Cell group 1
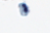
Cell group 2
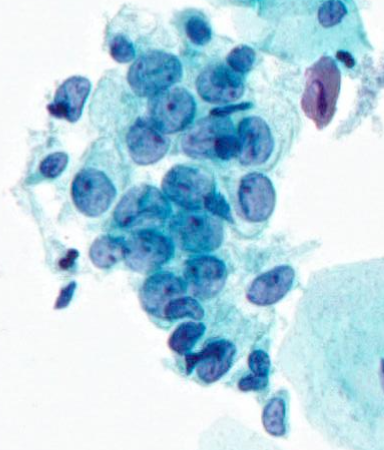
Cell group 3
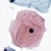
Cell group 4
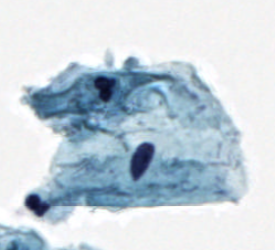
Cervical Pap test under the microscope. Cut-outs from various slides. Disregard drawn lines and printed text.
Cell group 1: polymorphonuclear neutrophil(s)
Cell group 2: endocervical cells with repair
Cell group 3: superficial squamous cell(s)
Cell group 4: intermediate squamous cell(s)